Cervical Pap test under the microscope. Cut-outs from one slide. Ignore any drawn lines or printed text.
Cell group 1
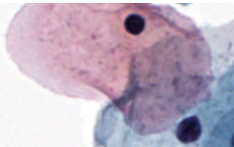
Finding: superficial squamous cell(s)
Category: normal cellular component
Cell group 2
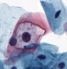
Finding: low-grade squamous intraepithelial lesion (LSIL)
Category: epithelial cell abnormality, squamous
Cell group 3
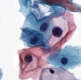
Finding: low-grade squamous intraepithelial lesion (LSIL)
Category: epithelial cell abnormality, squamous
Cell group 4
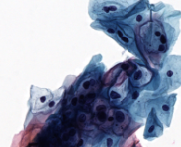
Finding: low-grade squamous intraepithelial lesion (LSIL)
Category: epithelial cell abnormality, squamous
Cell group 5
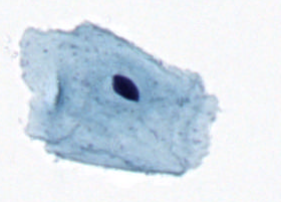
Finding: intermediate squamous cell(s)
Category: normal cellular component
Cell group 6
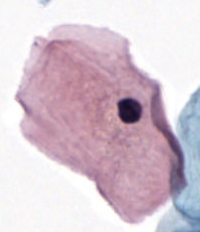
Finding: superficial squamous cell(s)
Category: normal cellular component